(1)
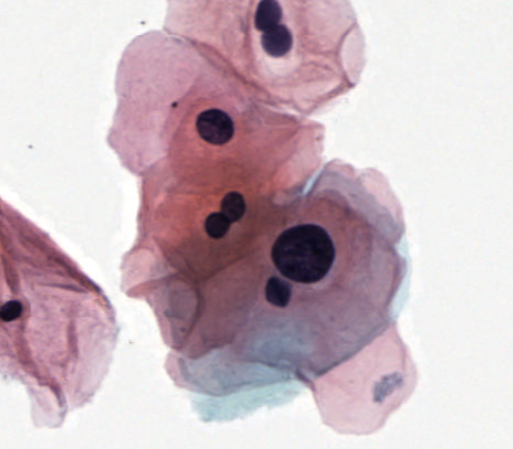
Cervical cytology, Papanicolaou stain.
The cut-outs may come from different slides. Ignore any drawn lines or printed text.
Read as low-grade squamous intraepithelial lesion (LSIL).
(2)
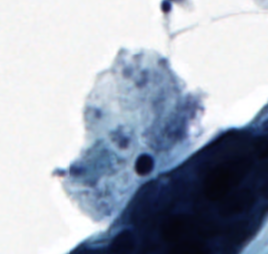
Read as shift in flora suggestive of bacterial vaginosis.
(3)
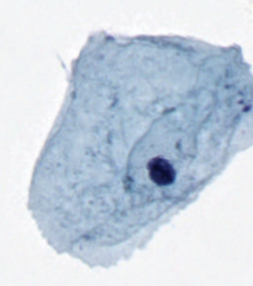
Intermediate squamous cell(s).
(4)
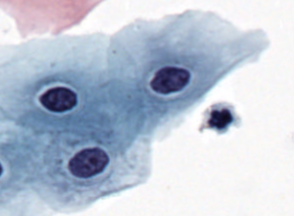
Squamous cell(s) with repair.
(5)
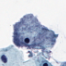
The finding here is shift in flora suggestive of bacterial vaginosis.
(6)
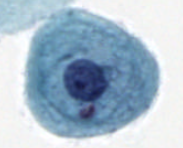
Interpretation: squamous metaplasia.
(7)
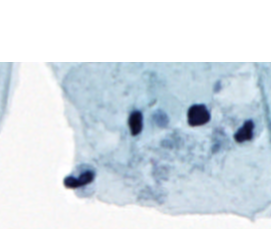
This shows intermediate squamous cell(s).
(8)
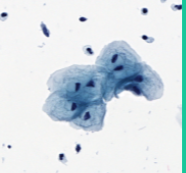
Intermediate squamous cell(s).